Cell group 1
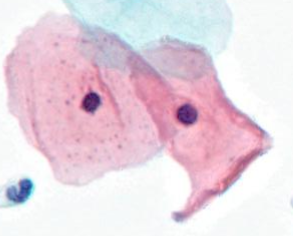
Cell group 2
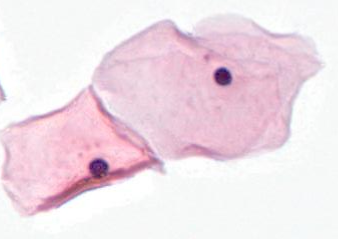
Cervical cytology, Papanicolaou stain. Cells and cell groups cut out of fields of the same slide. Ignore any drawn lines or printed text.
Cell group 1: superficial squamous cell(s)
Cell group 2: superficial squamous cell(s)